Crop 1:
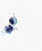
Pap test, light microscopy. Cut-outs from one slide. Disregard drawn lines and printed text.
Finding: polymorphonuclear neutrophil(s)
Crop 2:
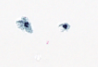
Finding: polymorphonuclear neutrophil(s)